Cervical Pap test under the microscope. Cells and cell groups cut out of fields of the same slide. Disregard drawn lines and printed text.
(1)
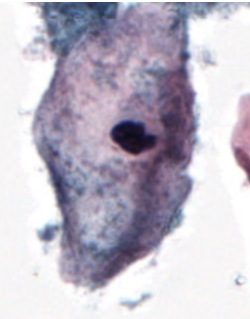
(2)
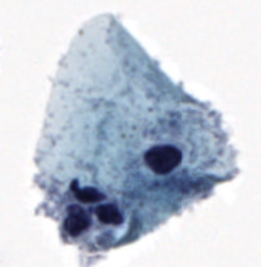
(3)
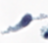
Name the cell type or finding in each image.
Image 1: shift in flora suggestive of bacterial vaginosis
Image 2: superficial squamous cell(s)
Image 3: endocervical glandular cell(s)